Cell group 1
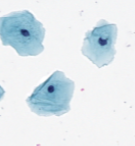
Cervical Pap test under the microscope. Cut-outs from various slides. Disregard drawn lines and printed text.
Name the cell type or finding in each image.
This shows intermediate squamous cell(s).
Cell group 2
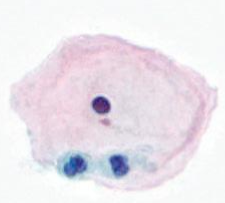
The finding here is superficial squamous cell(s).
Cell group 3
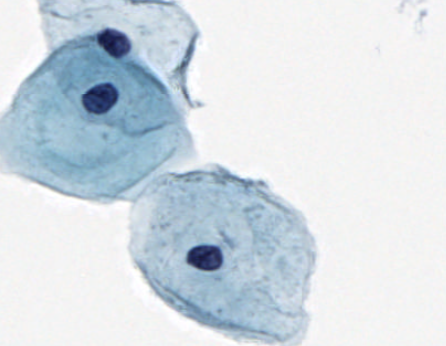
Read as intermediate squamous cell(s).
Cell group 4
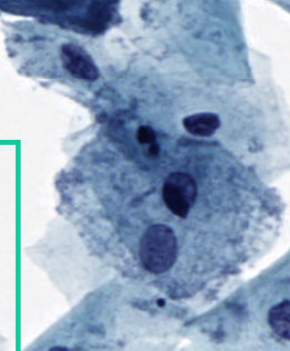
Interpretation: Gardnerella vaginalis.